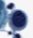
Pap test, light microscopy.
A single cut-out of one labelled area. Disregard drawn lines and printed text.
ASC-H.